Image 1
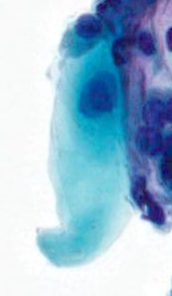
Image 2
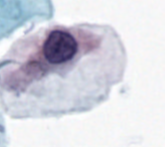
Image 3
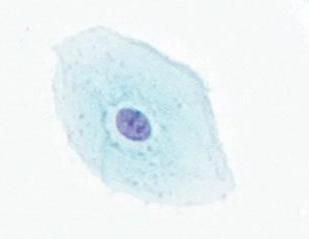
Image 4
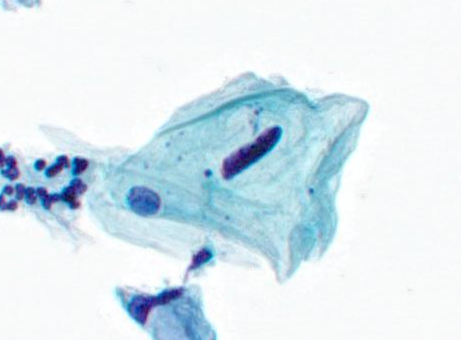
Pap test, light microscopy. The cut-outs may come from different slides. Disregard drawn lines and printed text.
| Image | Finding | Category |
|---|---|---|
| 1 | squamous metaplasia | non-neoplastic finding |
| 2 | intermediate squamous cell(s) | normal cellular component |
| 3 | intermediate squamous cell(s) | normal cellular component |
| 4 | ASC-US | epithelial cell abnormality, squamous |